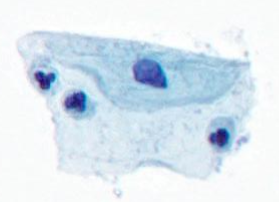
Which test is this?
Cervical Pap test under the microscope.
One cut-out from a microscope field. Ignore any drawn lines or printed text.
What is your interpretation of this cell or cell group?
Read as intermediate squamous cell(s).